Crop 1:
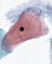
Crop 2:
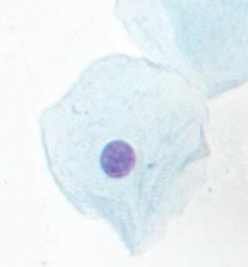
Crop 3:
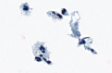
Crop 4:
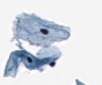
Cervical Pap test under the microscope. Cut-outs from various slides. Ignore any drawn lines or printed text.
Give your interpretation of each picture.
Crop 1: superficial squamous cell(s)
Crop 2: intermediate squamous cell(s)
Crop 3: polymorphonuclear neutrophil(s)
Crop 4: intermediate squamous cell(s)